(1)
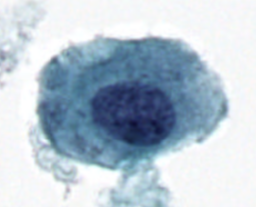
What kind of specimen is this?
Pap test, light microscopy.
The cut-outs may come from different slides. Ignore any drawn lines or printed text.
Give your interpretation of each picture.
ASC-H.
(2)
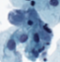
Read as shift in flora suggestive of bacterial vaginosis.
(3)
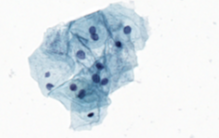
This shows shift in flora suggestive of bacterial vaginosis.
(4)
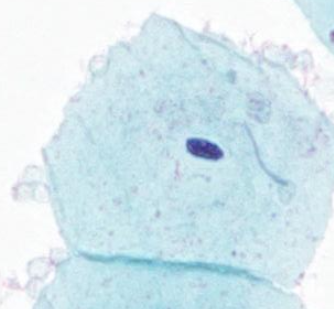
Superficial squamous cell(s). Category: normal cellular component.